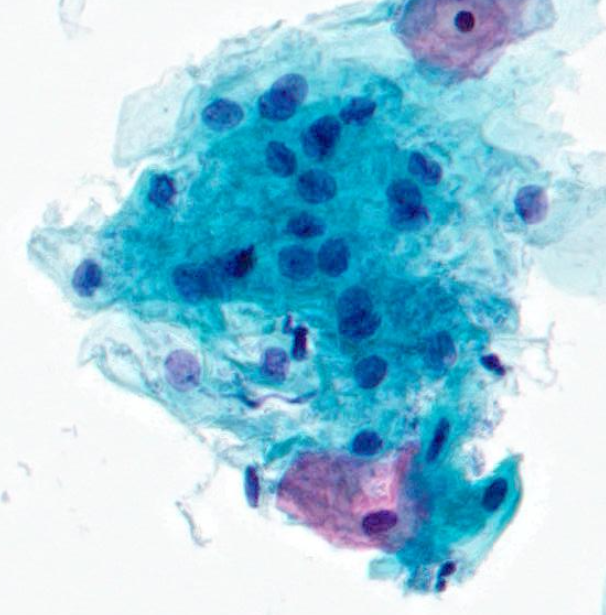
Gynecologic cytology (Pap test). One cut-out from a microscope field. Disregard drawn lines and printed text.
The finding here is squamous cell(s) with repair.